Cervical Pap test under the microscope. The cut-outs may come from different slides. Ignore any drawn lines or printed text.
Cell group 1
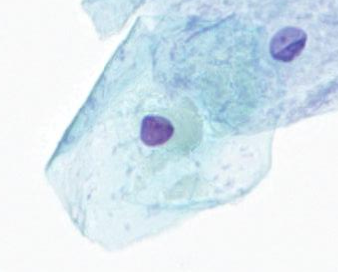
Interpretation: low-grade squamous intraepithelial lesion (LSIL).
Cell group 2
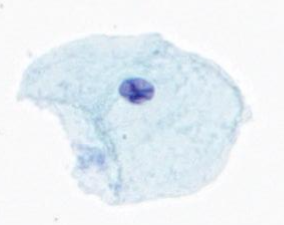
Intermediate squamous cell(s). Category: normal cellular component.
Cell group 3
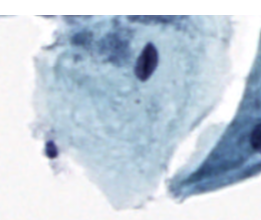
The finding here is intermediate squamous cell(s).
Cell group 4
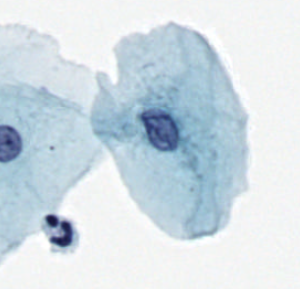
This shows intermediate squamous cell(s).
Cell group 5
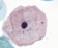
Interpretation: superficial squamous cell(s).
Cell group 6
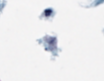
Trichomonas vaginalis. Category: organism.